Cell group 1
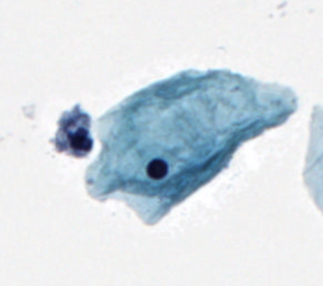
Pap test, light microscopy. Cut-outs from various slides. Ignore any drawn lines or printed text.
Seen here: superficial squamous cell(s) (category: normal cellular component).
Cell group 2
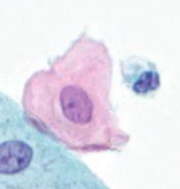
Interpretation: keratotic change.
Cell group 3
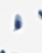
Endocervical cell(s).